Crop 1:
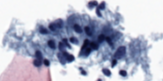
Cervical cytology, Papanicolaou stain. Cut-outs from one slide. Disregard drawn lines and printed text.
Endocervical cell(s).
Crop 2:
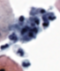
Read as polymorphonuclear neutrophil(s).
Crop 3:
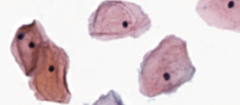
This shows superficial squamous cell(s).